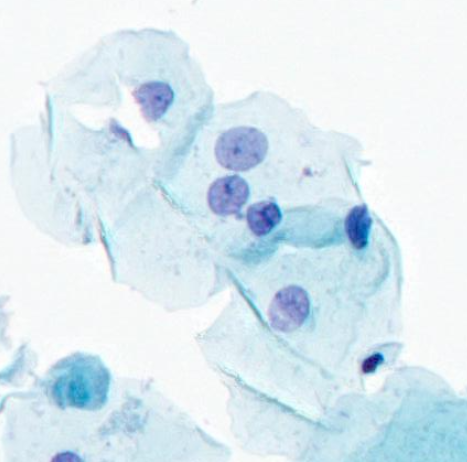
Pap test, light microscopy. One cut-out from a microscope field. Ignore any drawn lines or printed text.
{"finding": "intermediate squamous cell(s)", "category": "normal cellular component"}